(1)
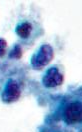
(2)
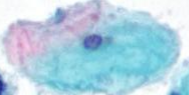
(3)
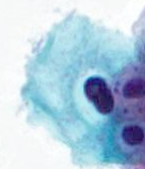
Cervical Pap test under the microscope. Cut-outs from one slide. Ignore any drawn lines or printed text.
Image 1: polymorphonuclear neutrophil(s)
Image 2: superficial squamous cell(s)
Image 3: atypical squamous cells of undetermined significance (ASC-US)